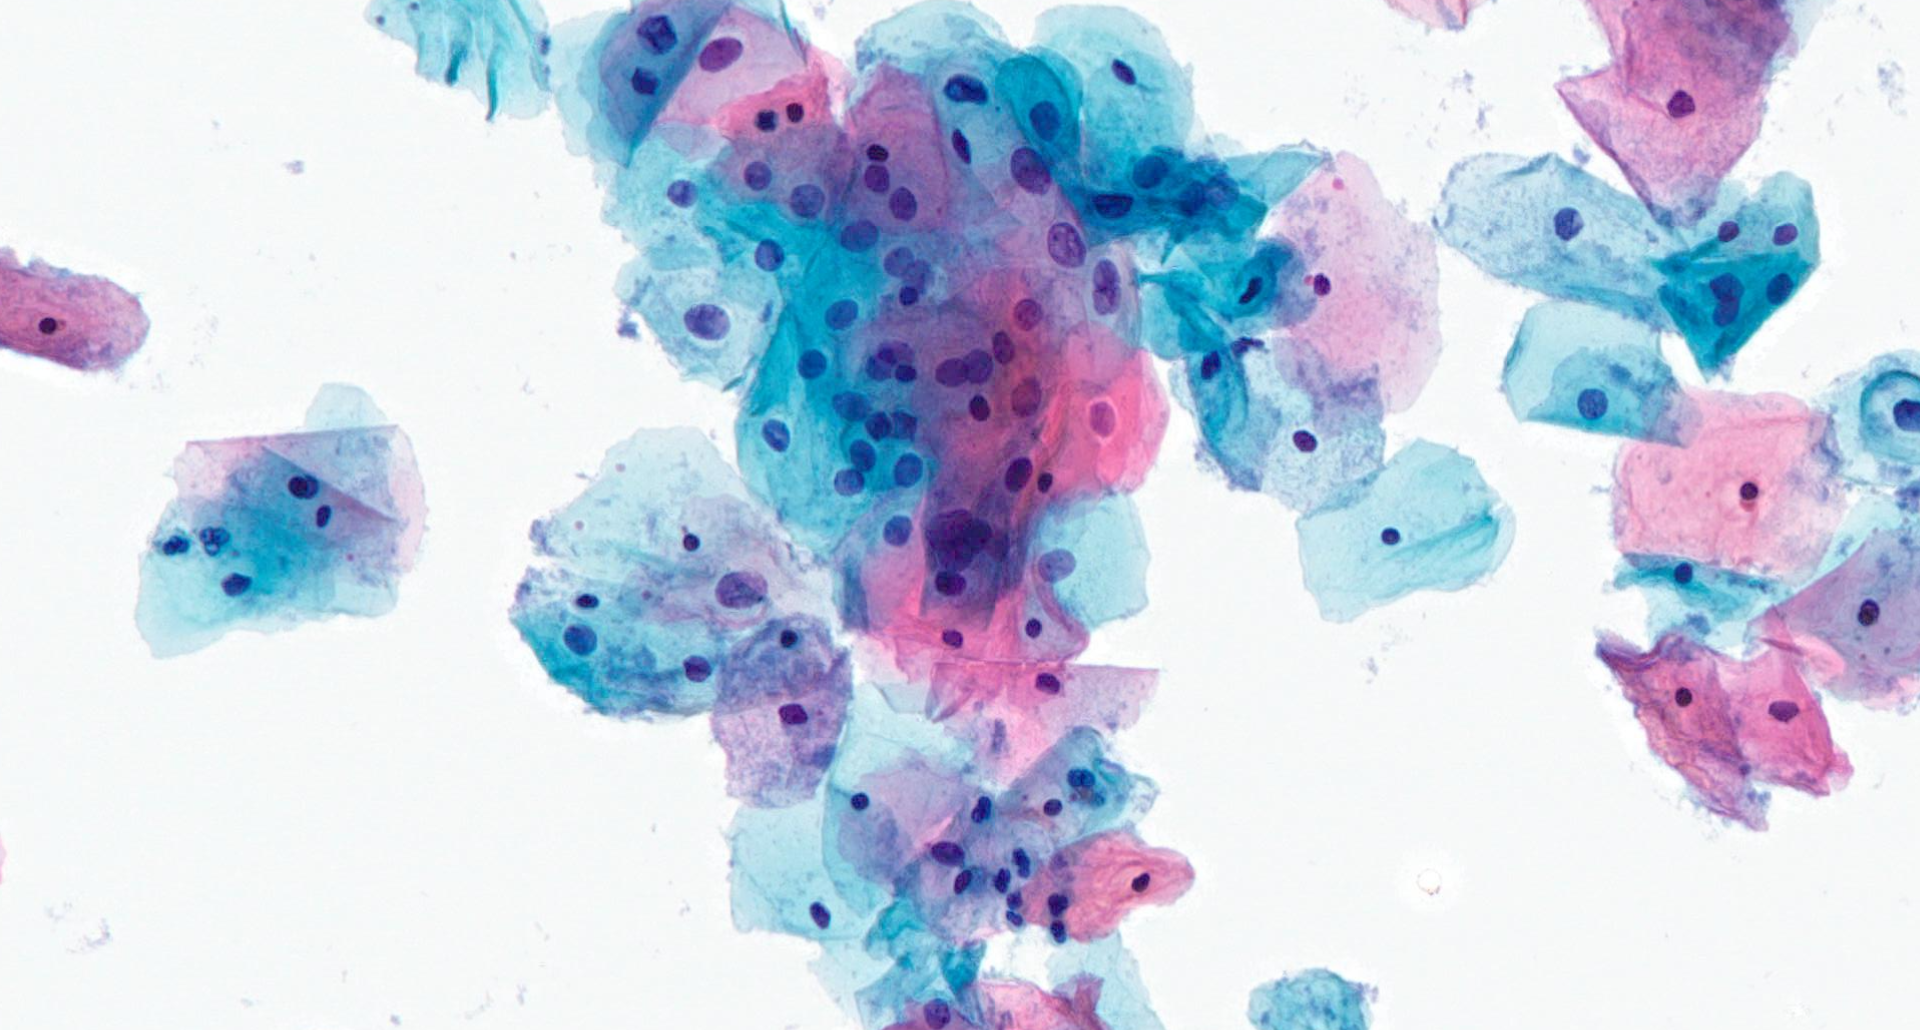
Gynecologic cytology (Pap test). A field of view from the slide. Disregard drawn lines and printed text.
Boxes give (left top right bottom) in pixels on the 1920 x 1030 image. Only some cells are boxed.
1. Superficial squamous cell(s): (86 372 471 672)
2. Intermediate squamous cell(s): (1428 99 1832 466)
3. Superficial squamous cell(s): (1575 609 1773 861)